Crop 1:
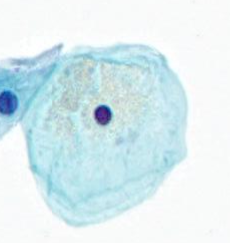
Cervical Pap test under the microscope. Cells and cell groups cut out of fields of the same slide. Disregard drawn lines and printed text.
The finding here is superficial squamous cell(s).
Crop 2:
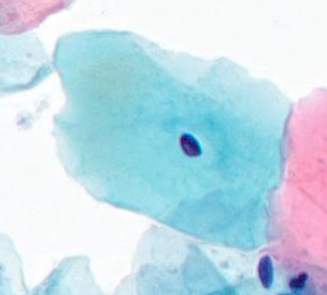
Superficial squamous cell(s). Category: normal cellular component.
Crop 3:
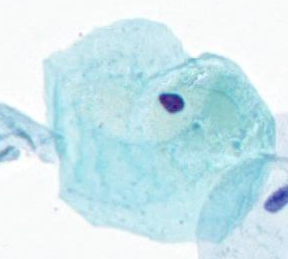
Interpretation: superficial squamous cell(s).
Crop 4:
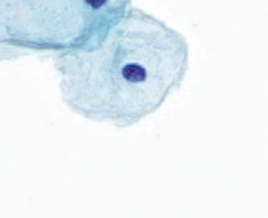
Read as superficial squamous cell(s).